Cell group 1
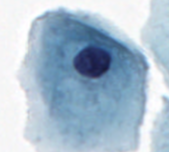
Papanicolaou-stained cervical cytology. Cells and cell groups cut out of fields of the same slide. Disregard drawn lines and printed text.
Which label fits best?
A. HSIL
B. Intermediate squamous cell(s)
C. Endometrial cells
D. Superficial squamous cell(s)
B. Intermediate squamous cell(s)
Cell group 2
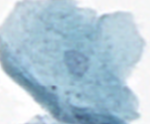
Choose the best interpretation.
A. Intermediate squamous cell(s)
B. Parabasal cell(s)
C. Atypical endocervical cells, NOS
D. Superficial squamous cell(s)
A. Intermediate squamous cell(s)
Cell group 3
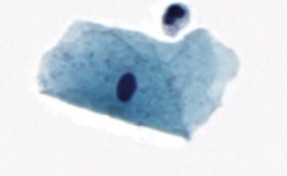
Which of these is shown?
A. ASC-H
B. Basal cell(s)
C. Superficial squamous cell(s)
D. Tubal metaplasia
C. Superficial squamous cell(s)